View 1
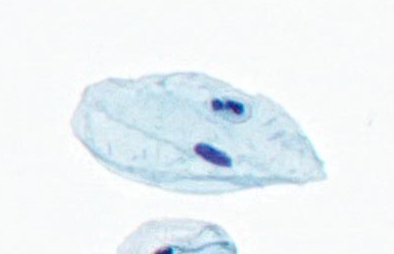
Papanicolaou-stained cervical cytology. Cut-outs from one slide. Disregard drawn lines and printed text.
The finding here is superficial squamous cell(s).
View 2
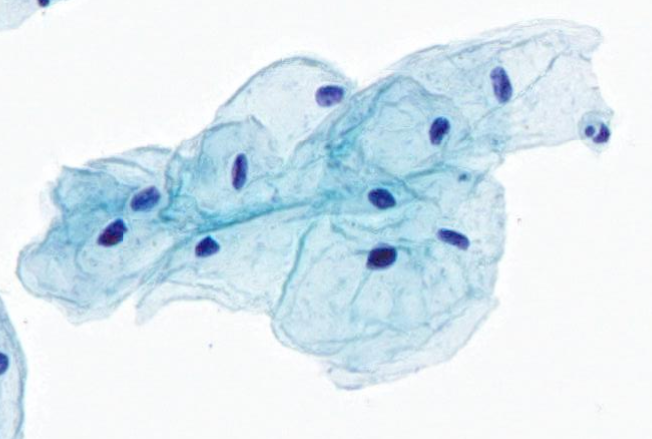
Read as intermediate squamous cell(s).
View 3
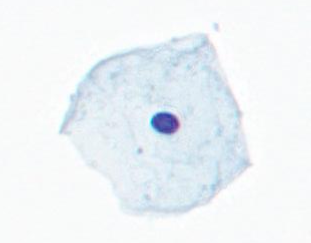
This shows superficial squamous cell(s).